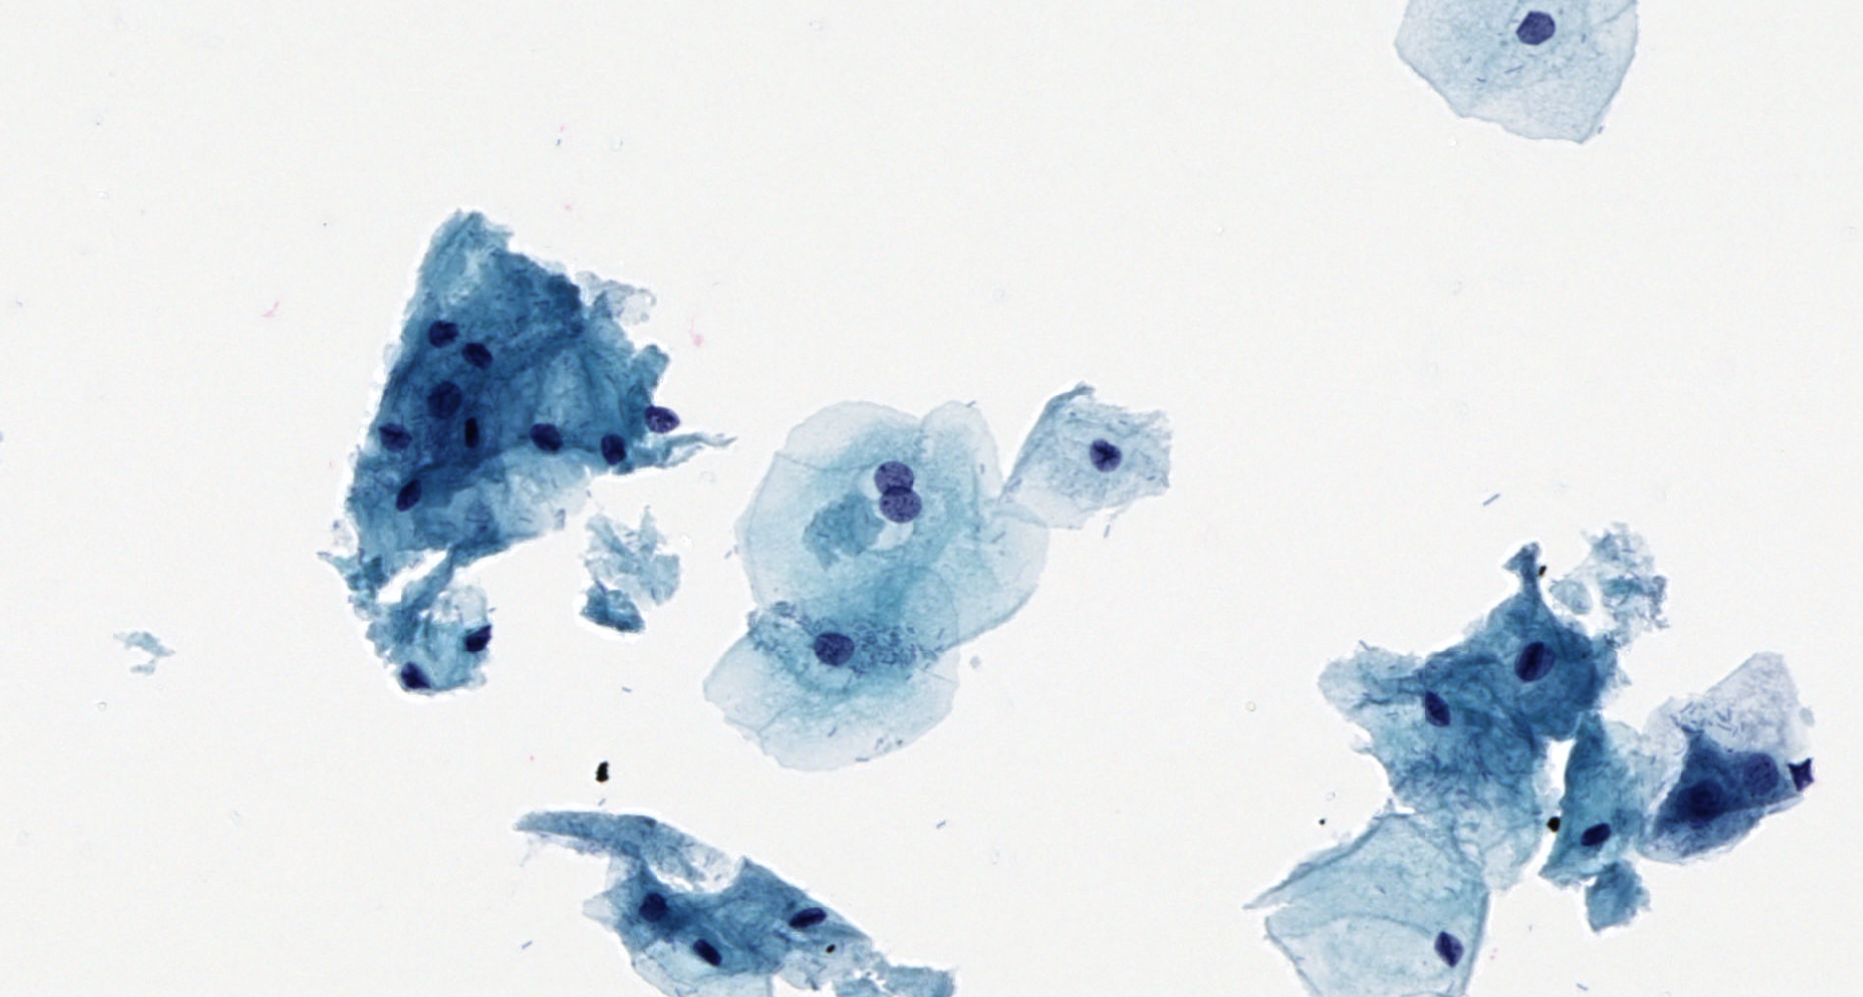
Cervical Pap test under the microscope.
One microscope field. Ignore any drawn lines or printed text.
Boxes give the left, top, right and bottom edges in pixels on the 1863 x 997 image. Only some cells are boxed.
1. Intermediate squamous cell(s): left=695, top=364, right=1087, bottom=782